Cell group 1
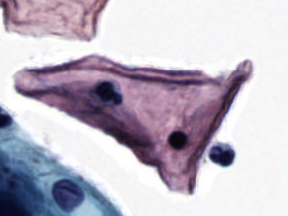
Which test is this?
Pap test, light microscopy.
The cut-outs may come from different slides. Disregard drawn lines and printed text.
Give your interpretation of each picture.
Seen here: superficial squamous cell(s) (category: normal cellular component).
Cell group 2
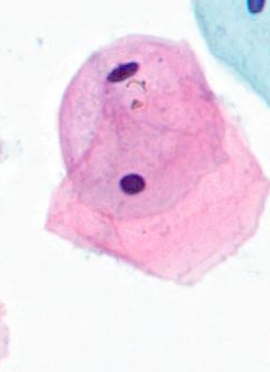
Superficial squamous cell(s). Category: normal cellular component.
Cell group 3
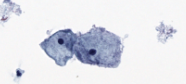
Gardnerella vaginalis (shift in flora suggestive of bacterial vaginosis). Category: organism.
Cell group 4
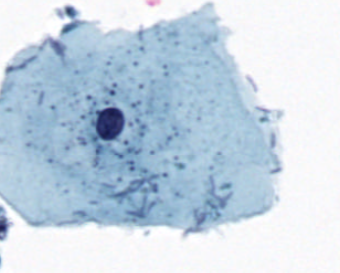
Interpretation: superficial squamous cell(s).
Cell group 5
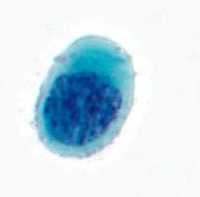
The finding here is HSIL.
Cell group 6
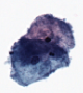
Read as Gardnerella vaginalis (shift in flora suggestive of bacterial vaginosis).
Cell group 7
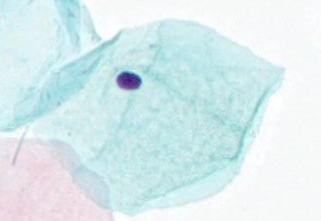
Superficial squamous cell(s). Category: normal cellular component.
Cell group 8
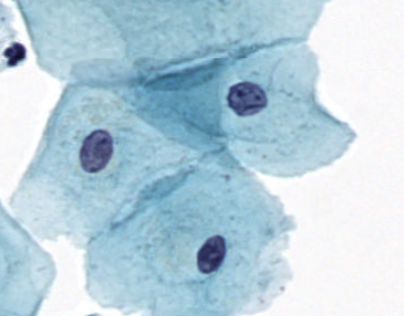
Seen here: intermediate squamous cell(s) (category: normal cellular component).